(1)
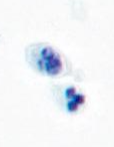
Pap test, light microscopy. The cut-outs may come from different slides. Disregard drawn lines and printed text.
Read as neutrophil(s).
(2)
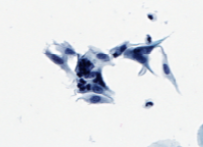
Endocervical glandular cell(s).
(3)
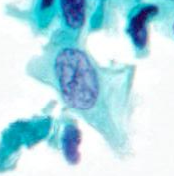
LSIL.
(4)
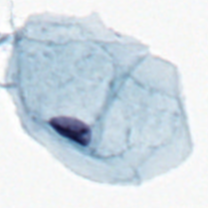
Interpretation: superficial squamous cell(s).
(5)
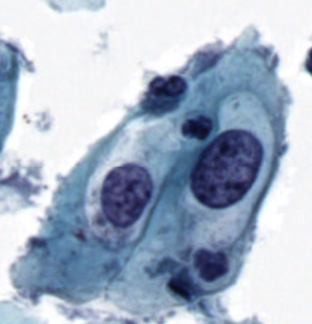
LSIL. Category: epithelial cell abnormality, squamous.